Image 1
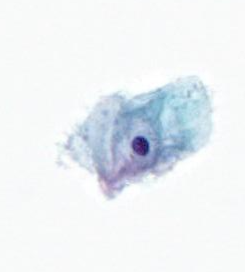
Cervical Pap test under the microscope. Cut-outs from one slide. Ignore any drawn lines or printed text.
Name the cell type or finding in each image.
This shows superficial squamous cell(s).
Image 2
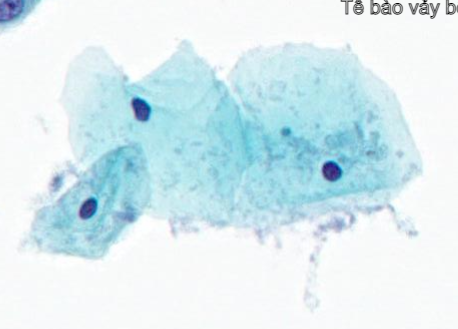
The finding here is superficial squamous cell(s).
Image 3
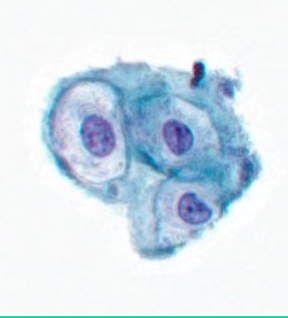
Seen here: low-grade squamous intraepithelial lesion (LSIL) (category: epithelial cell abnormality, squamous).